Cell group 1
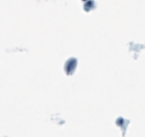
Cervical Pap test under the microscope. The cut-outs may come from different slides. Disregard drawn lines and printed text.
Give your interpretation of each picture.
Interpretation: Trichomonas vaginalis.
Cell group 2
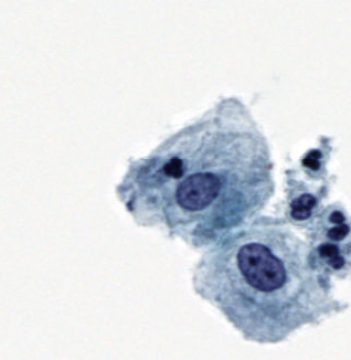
This shows squamous metaplasia.